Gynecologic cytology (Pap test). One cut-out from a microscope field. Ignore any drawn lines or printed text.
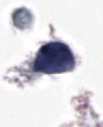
HSIL. Category: epithelial cell abnormality, squamous.